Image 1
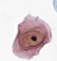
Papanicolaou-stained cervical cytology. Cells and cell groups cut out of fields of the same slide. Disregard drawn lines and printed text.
Finding: superficial squamous cell(s)
Category: normal cellular component
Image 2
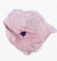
Finding: superficial squamous cell(s)
Category: normal cellular component
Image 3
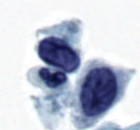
Finding: HSIL
Category: epithelial cell abnormality, squamous
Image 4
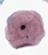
Finding: superficial squamous cell(s)
Category: normal cellular component
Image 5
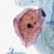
Finding: superficial squamous cell(s)
Category: normal cellular component